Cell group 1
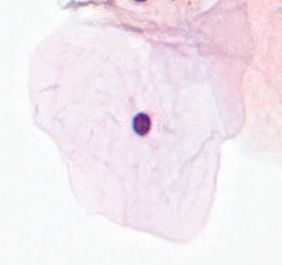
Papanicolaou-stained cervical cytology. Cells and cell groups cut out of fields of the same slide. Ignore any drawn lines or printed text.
Finding: superficial squamous cell(s)
Category: normal cellular component
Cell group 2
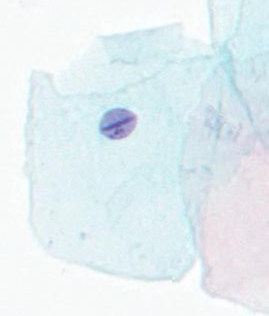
Finding: intermediate squamous cell(s)
Category: normal cellular component
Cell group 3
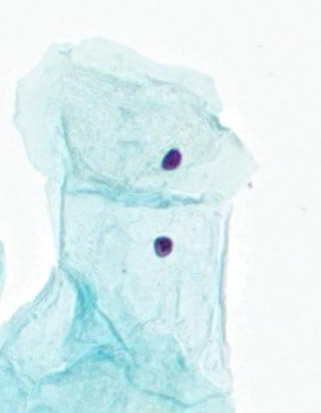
Finding: superficial squamous cell(s)
Category: normal cellular component
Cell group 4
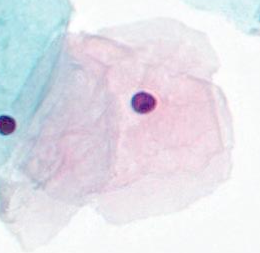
Finding: superficial squamous cell(s)
Category: normal cellular component